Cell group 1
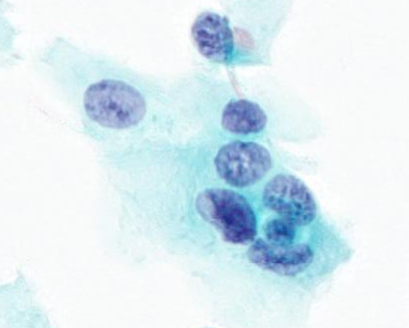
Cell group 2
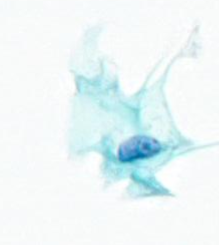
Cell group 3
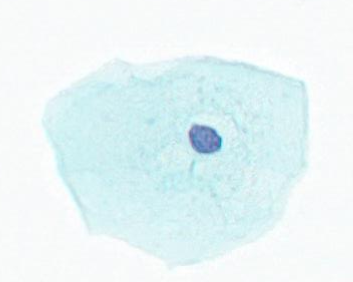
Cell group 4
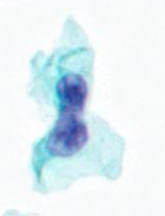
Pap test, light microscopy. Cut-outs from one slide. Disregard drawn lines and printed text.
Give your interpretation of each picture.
Cell group 1: ASC-H
Cell group 2: ASC-US
Cell group 3: intermediate squamous cell(s)
Cell group 4: ASC-US